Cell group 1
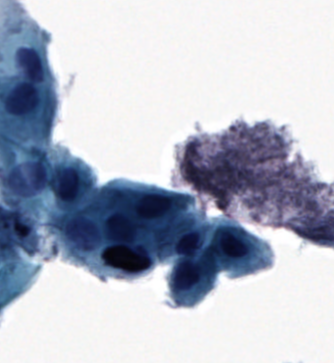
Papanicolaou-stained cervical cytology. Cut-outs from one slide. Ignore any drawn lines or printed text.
Squamous metaplasia. Category: non-neoplastic finding.
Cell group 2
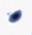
Seen here: squamous metaplasia (category: non-neoplastic finding).
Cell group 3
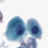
Read as squamous metaplasia.
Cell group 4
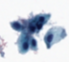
Seen here: squamous metaplasia (category: non-neoplastic finding).
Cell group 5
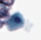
Seen here: squamous metaplasia (category: non-neoplastic finding).
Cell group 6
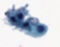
Squamous metaplasia.